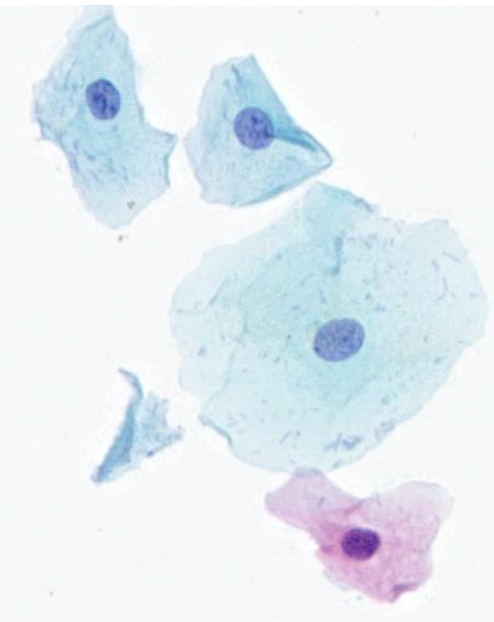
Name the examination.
Cervical cytology, Papanicolaou stain.
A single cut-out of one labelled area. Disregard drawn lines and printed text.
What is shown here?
Intermediate squamous cell(s). Category: normal cellular component.